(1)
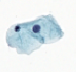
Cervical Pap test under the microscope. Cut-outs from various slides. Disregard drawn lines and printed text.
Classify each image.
Read as intermediate squamous cell(s).
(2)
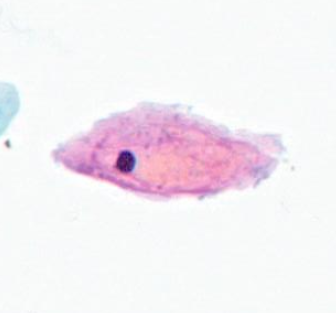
Interpretation: superficial squamous cell(s).
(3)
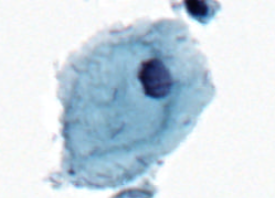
Intermediate squamous cell(s). Category: normal cellular component.
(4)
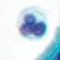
This shows neutrophil(s).
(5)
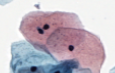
Interpretation: superficial squamous cell(s).